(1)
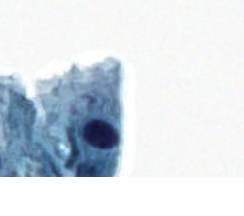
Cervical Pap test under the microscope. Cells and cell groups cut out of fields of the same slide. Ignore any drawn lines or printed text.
Intermediate squamous cell(s). Category: normal cellular component.
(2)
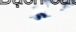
Interpretation: neutrophil(s).
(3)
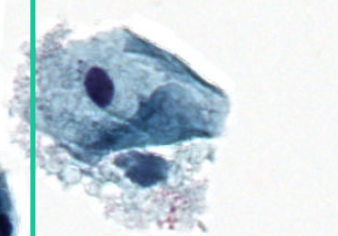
Seen here: intermediate squamous cell(s) (category: normal cellular component).
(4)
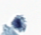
Neutrophil(s).